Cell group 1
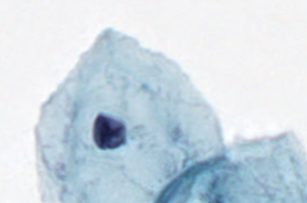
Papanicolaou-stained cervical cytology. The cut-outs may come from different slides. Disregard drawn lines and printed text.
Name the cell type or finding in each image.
Intermediate squamous cell(s). Category: normal cellular component.
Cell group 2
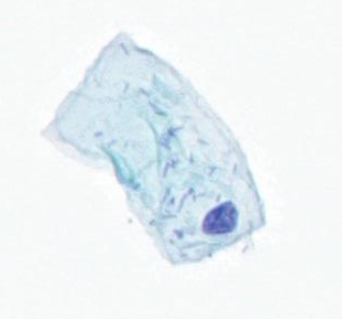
The finding here is intermediate squamous cell(s).
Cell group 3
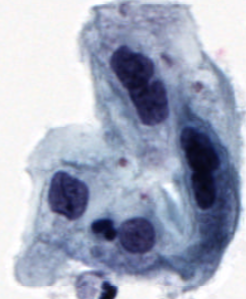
The finding here is LSIL.
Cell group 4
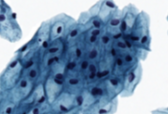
The finding here is intermediate squamous cell(s).
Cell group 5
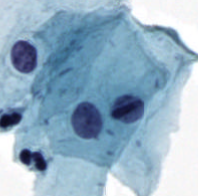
Seen here: intermediate squamous cell(s) (category: normal cellular component).
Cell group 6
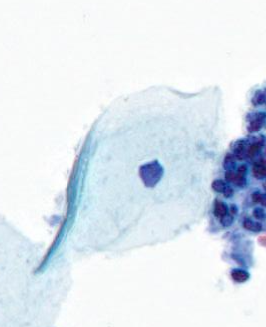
Seen here: superficial squamous cell(s) (category: normal cellular component).
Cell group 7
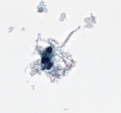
Interpretation: fungal organisms morphologically consistent with Candida spp.
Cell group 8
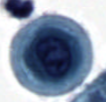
This shows basal cell(s).